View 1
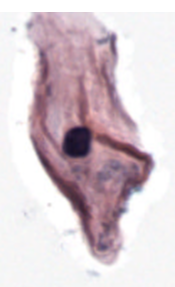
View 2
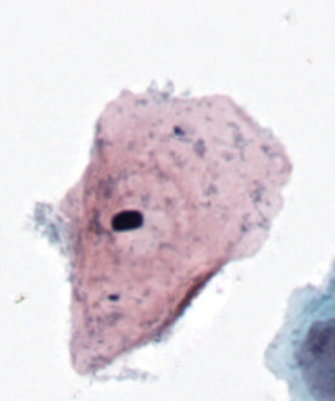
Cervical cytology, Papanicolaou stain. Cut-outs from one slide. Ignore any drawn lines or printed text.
View 1: superficial squamous cell(s)
View 2: superficial squamous cell(s)